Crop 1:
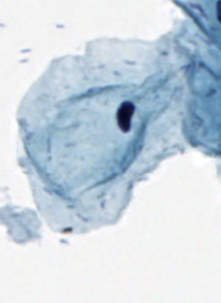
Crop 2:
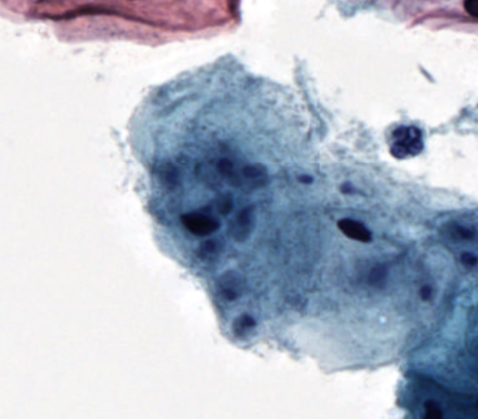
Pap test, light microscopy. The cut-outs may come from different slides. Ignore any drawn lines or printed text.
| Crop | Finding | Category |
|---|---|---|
| 1 | superficial squamous cell(s) | normal cellular component |
| 2 | Trichomonas vaginalis | organism |